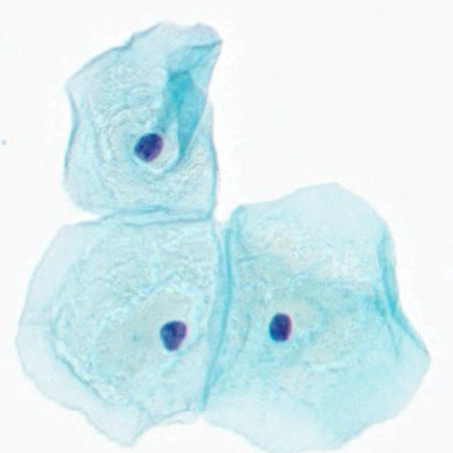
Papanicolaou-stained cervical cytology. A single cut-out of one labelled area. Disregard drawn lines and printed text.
Intermediate squamous cell(s).